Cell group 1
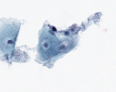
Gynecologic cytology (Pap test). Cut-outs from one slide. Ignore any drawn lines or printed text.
Read as squamous cell(s) with a perinuclear halo.
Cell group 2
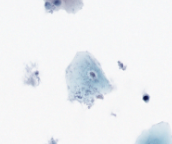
Read as squamous cell(s) with a perinuclear halo.